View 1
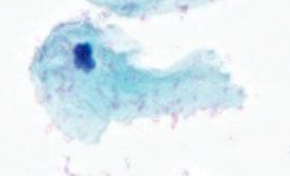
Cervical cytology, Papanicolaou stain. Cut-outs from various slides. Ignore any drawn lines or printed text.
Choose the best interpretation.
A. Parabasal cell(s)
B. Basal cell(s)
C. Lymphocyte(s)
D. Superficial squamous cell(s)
D. Superficial squamous cell(s)
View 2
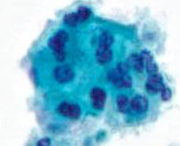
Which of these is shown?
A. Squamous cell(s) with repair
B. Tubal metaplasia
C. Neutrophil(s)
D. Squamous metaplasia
C. Neutrophil(s)